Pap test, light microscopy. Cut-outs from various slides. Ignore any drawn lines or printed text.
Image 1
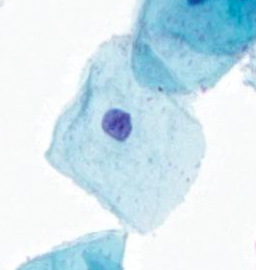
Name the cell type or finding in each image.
This shows intermediate squamous cell(s).
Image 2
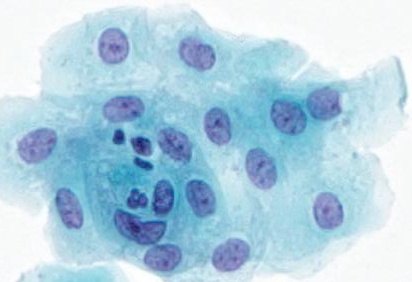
The finding here is intermediate squamous cell(s).
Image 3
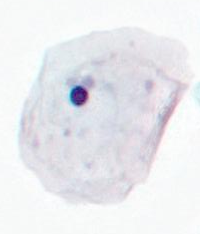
Seen here: superficial squamous cell(s) (category: normal cellular component).
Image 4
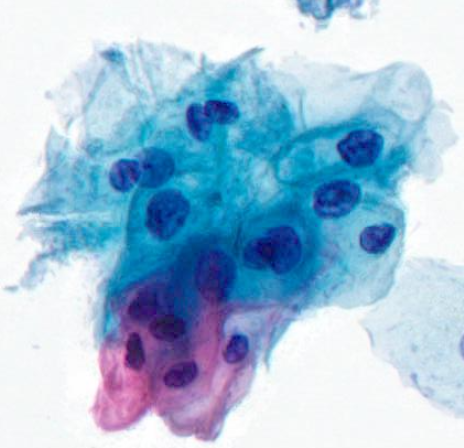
ASC-US.
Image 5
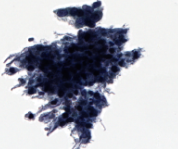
High-grade squamous intraepithelial lesion (HSIL).